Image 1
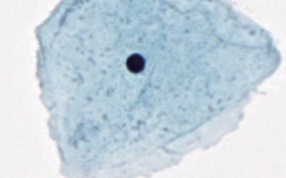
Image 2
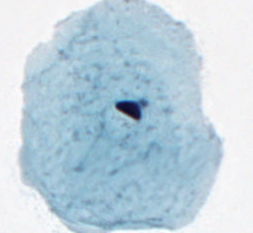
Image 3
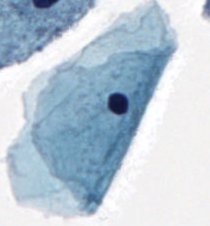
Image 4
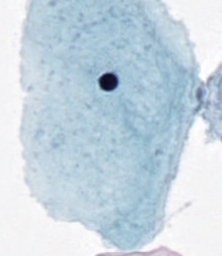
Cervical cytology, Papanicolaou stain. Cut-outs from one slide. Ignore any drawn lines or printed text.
Image 1: superficial squamous cell(s)
Image 2: superficial squamous cell(s)
Image 3: superficial squamous cell(s)
Image 4: superficial squamous cell(s)